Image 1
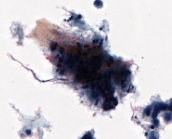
Papanicolaou-stained cervical cytology.
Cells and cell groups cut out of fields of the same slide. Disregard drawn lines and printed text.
Finding: squamous cell carcinoma (SCC)
Category: epithelial cell abnormality, squamous
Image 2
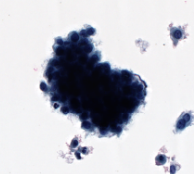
Finding: ASC-H
Category: epithelial cell abnormality, squamous